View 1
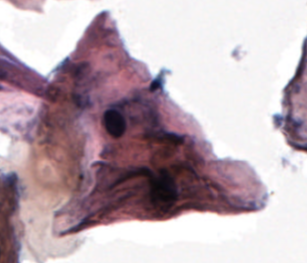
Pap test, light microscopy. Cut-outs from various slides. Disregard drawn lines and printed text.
Superficial squamous cell(s). Category: normal cellular component.
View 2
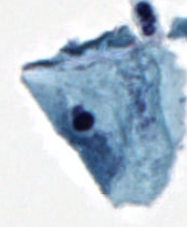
Superficial squamous cell(s). Category: normal cellular component.